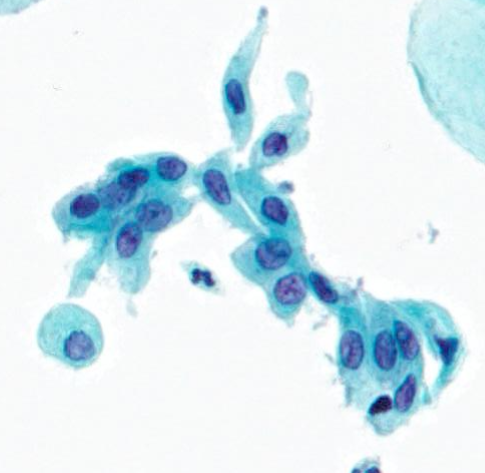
Cervical Pap test under the microscope.
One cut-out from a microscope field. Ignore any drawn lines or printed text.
Interpretation: atypical squamous cells of undetermined significance (ASC-US).